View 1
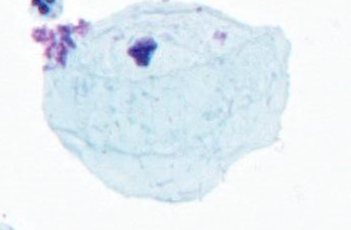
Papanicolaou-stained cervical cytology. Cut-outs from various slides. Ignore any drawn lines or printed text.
The finding here is intermediate squamous cell(s).
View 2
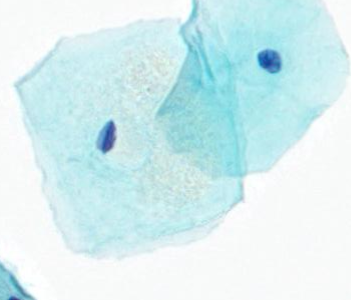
The finding here is intermediate squamous cell(s).
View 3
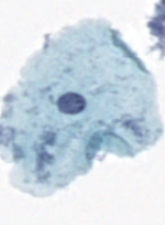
This shows intermediate squamous cell(s).
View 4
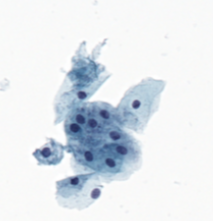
Seen here: intermediate squamous cell(s) (category: normal cellular component).